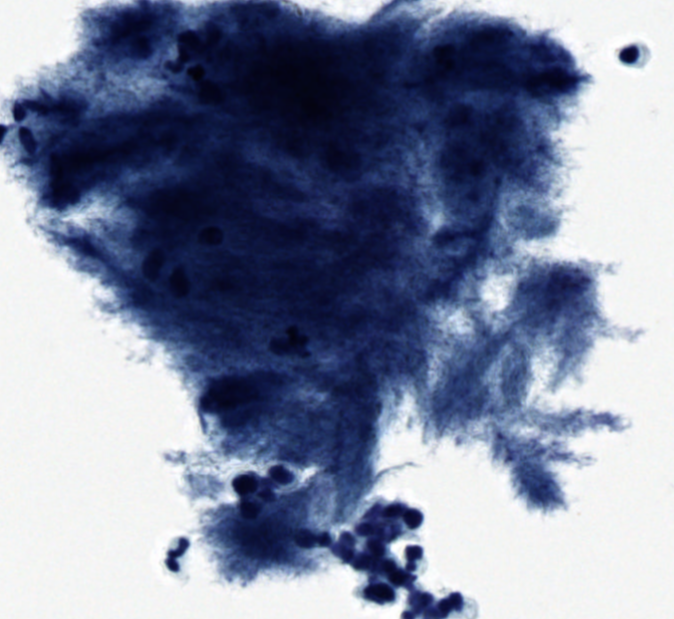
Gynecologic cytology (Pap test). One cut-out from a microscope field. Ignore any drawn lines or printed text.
Interpretation: bacteria morphologically consistent with Actinomyces spp.